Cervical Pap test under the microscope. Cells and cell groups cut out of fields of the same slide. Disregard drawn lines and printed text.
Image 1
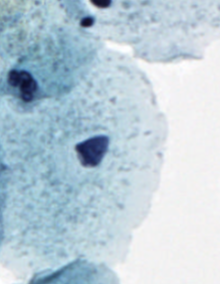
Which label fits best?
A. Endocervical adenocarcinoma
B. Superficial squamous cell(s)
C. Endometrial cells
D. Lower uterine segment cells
B. Superficial squamous cell(s)
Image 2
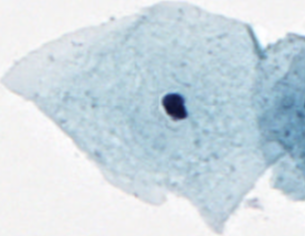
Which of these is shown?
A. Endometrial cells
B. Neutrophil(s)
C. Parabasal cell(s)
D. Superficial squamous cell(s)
D. Superficial squamous cell(s)
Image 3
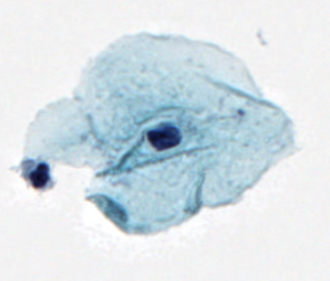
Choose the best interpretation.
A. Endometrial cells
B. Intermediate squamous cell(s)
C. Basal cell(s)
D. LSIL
B. Intermediate squamous cell(s)